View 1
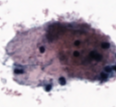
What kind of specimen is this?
Cervical Pap test under the microscope.
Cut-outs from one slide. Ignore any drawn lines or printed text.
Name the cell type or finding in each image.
This shows Gardnerella vaginalis (shift in flora suggestive of bacterial vaginosis).
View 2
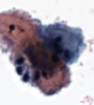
Interpretation: Gardnerella vaginalis (shift in flora suggestive of bacterial vaginosis).
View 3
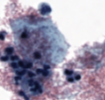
Gardnerella vaginalis (shift in flora suggestive of bacterial vaginosis).
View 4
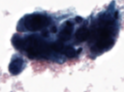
HSV-infected cell(s). Category: organism.
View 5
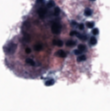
Gardnerella vaginalis (shift in flora suggestive of bacterial vaginosis). Category: organism.